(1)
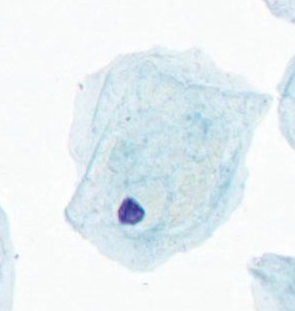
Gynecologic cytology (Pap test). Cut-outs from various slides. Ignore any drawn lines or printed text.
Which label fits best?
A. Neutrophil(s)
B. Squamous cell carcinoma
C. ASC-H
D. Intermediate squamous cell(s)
D. Intermediate squamous cell(s)
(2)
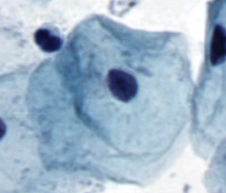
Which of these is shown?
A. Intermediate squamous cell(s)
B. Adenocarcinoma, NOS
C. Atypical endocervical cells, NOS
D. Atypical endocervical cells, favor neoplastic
A. Intermediate squamous cell(s)
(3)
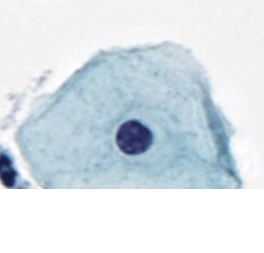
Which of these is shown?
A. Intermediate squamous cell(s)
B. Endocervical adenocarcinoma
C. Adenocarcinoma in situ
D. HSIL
A. Intermediate squamous cell(s)